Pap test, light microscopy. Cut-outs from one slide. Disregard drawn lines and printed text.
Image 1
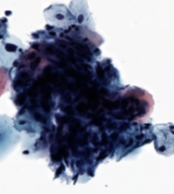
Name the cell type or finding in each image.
Endocervical cell(s). Category: normal cellular component.
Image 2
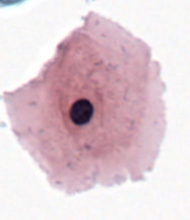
Superficial squamous cell(s).
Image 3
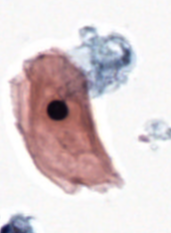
Superficial squamous cell(s).
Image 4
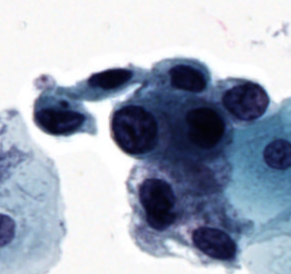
Read as HSIL.